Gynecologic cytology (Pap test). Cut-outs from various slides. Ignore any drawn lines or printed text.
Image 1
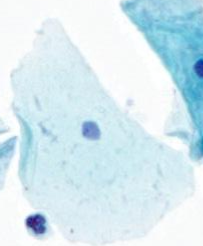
Seen here: intermediate squamous cell(s) (category: normal cellular component).
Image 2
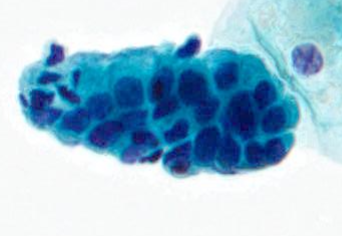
Read as endocervical cell(s).
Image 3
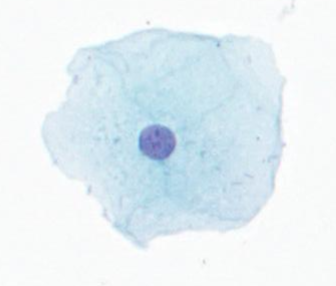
Seen here: intermediate squamous cell(s) (category: normal cellular component).
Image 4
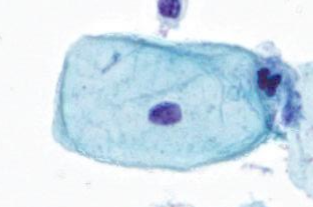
Seen here: intermediate squamous cell(s) (category: normal cellular component).
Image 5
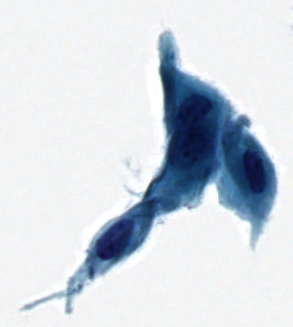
This shows squamous metaplasia.
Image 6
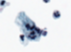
Neutrophil(s).
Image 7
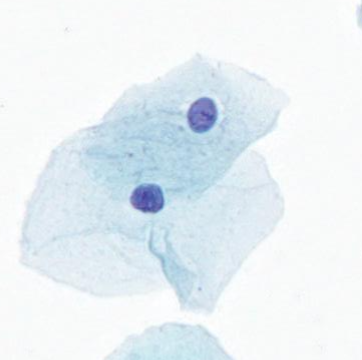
Intermediate squamous cell(s). Category: normal cellular component.
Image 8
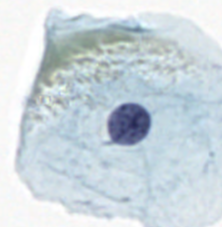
Intermediate squamous cell(s).